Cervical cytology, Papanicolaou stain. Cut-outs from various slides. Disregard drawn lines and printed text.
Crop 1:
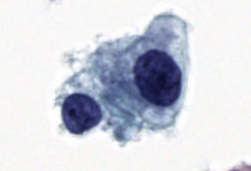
This shows LSIL.
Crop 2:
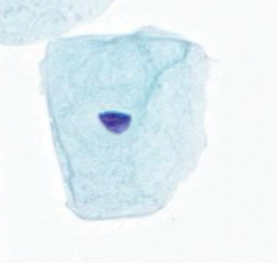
Interpretation: intermediate squamous cell(s).